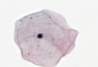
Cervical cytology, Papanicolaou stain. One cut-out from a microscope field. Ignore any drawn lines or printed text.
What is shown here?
Read as superficial squamous cell(s).